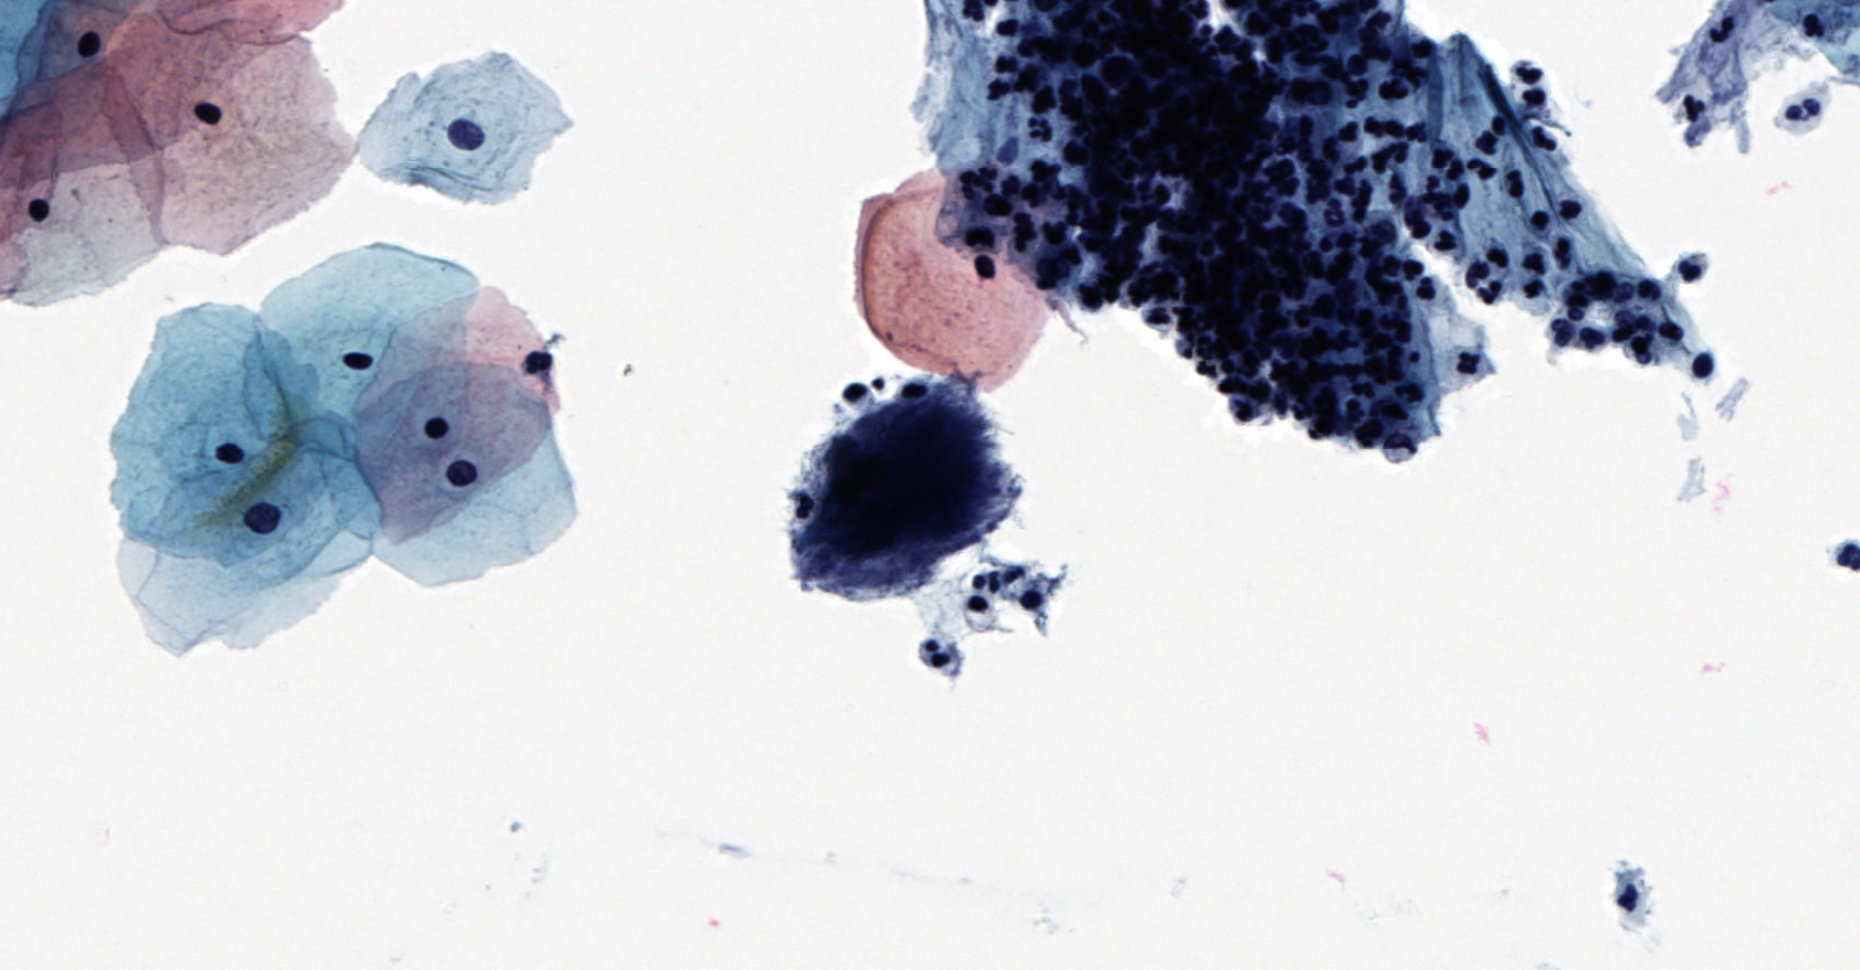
Gynecologic cytology (Pap test).
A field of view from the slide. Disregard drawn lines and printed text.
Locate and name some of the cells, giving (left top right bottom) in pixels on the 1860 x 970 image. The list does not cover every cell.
Superficial squamous cell(s) at (0 10 312 316)
Intermediate squamous cell(s) at (99 417 397 672)
Intermediate squamous cell(s) at (295 337 601 596)
Intermediate squamous cell(s) at (332 14 636 213)
Actinomyces spp. at (700 352 1089 652)